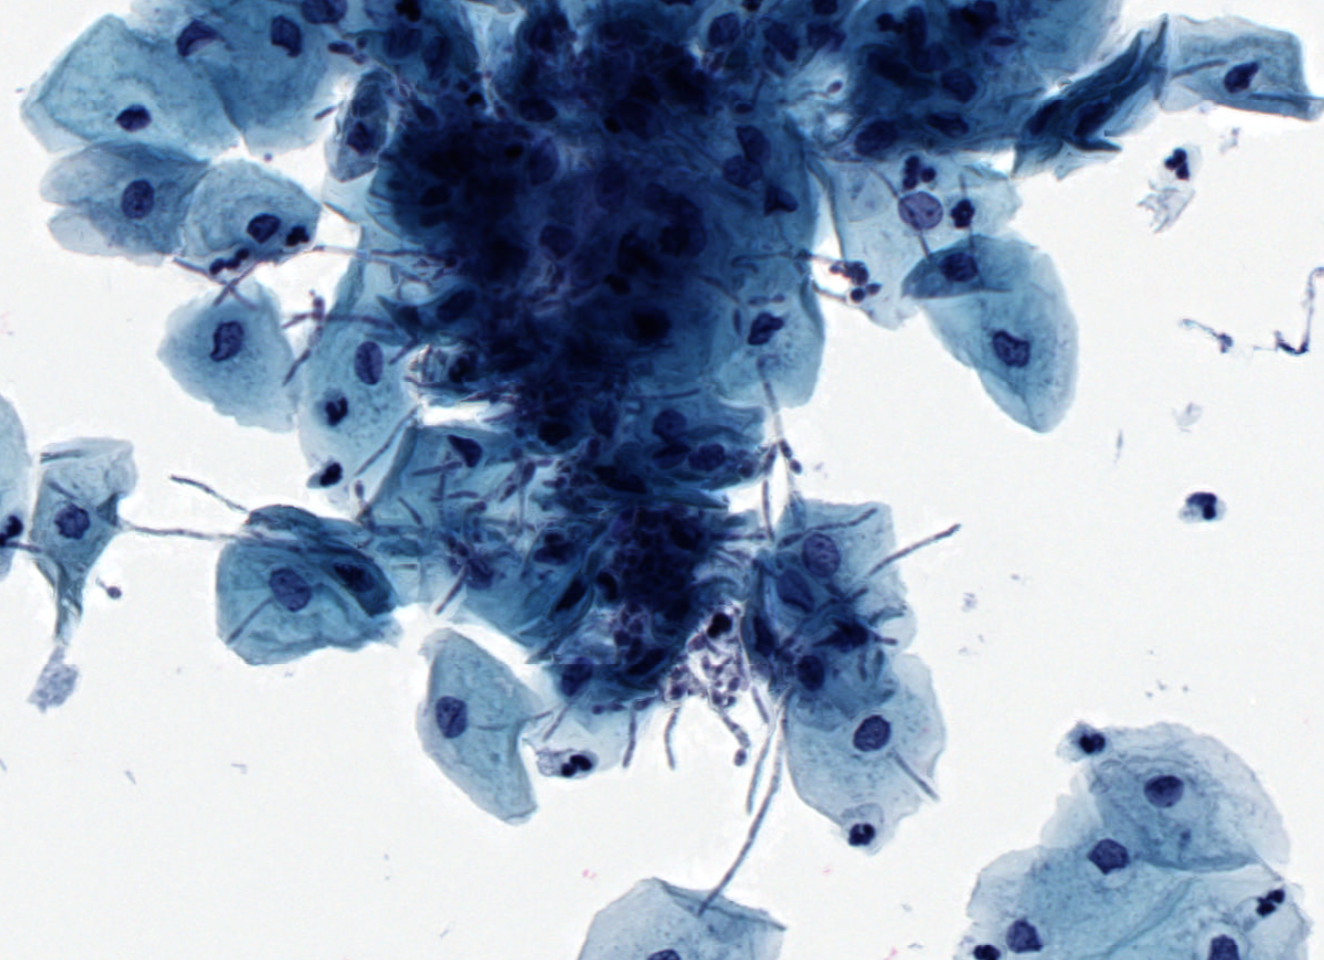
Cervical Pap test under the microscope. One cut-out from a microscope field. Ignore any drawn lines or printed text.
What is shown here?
Candida spp.